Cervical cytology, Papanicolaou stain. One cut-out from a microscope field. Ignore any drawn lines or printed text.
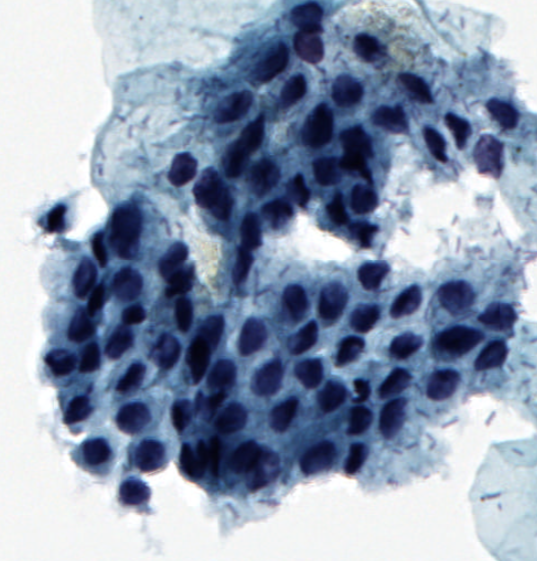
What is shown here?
The finding here is endocervical cell(s).